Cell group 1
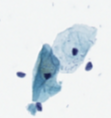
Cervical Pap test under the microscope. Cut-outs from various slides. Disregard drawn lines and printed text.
The finding here is superficial squamous cell(s).
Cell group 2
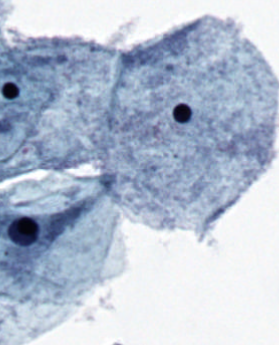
This shows Gardnerella vaginalis (shift in flora suggestive of bacterial vaginosis).
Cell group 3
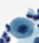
Seen here: parabasal cell(s) (category: normal cellular component).